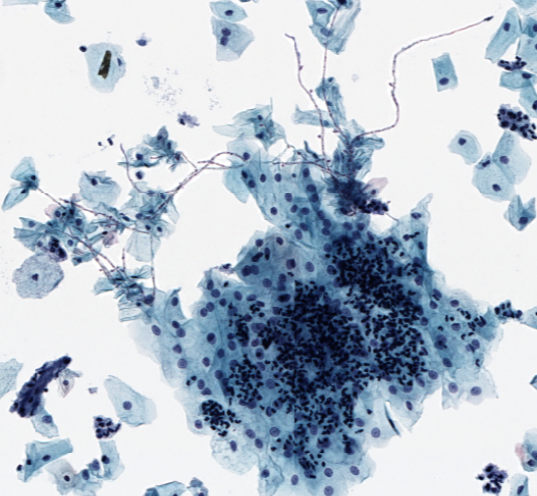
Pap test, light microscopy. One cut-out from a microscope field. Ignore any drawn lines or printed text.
Finding: Candida spp.
Category: organism